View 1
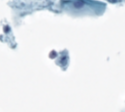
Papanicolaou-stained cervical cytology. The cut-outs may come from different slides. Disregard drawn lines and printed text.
Interpretation: Trichomonas vaginalis.
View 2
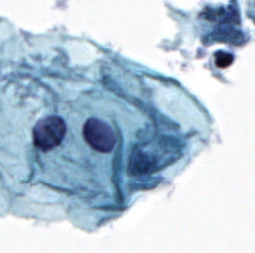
Read as intermediate squamous cell(s).
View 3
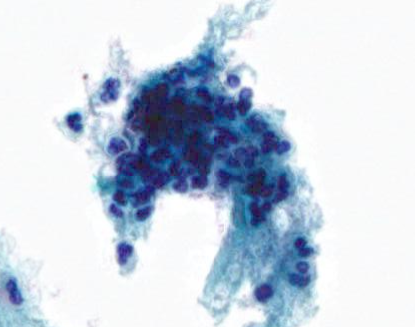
Interpretation: neutrophil(s).